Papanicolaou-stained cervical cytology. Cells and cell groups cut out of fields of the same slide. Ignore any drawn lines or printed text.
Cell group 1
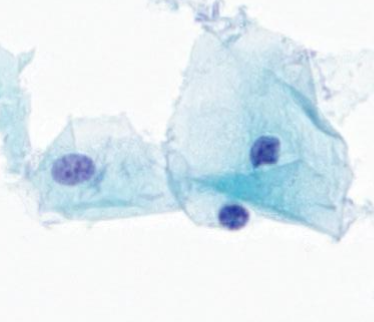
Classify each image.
Read as intermediate squamous cell(s).
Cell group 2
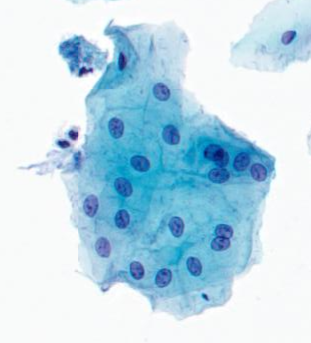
This shows intermediate squamous cell(s).
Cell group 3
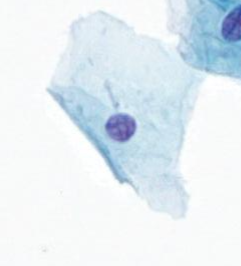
Intermediate squamous cell(s). Category: normal cellular component.
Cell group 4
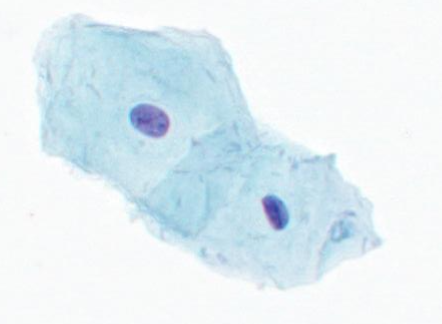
Seen here: intermediate squamous cell(s) (category: normal cellular component).